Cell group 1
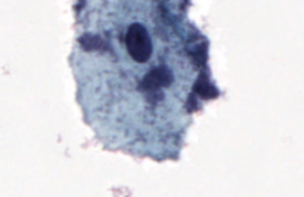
Cervical Pap test under the microscope.
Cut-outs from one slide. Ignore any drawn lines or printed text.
Finding: Gardnerella vaginalis (shift in flora suggestive of bacterial vaginosis)
Category: organism
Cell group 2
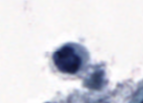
Finding: lymphocyte(s)
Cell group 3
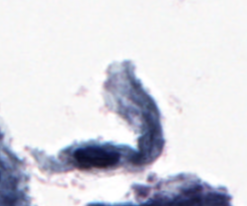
Finding: endocervical glandular cell(s)
Category: normal cellular component